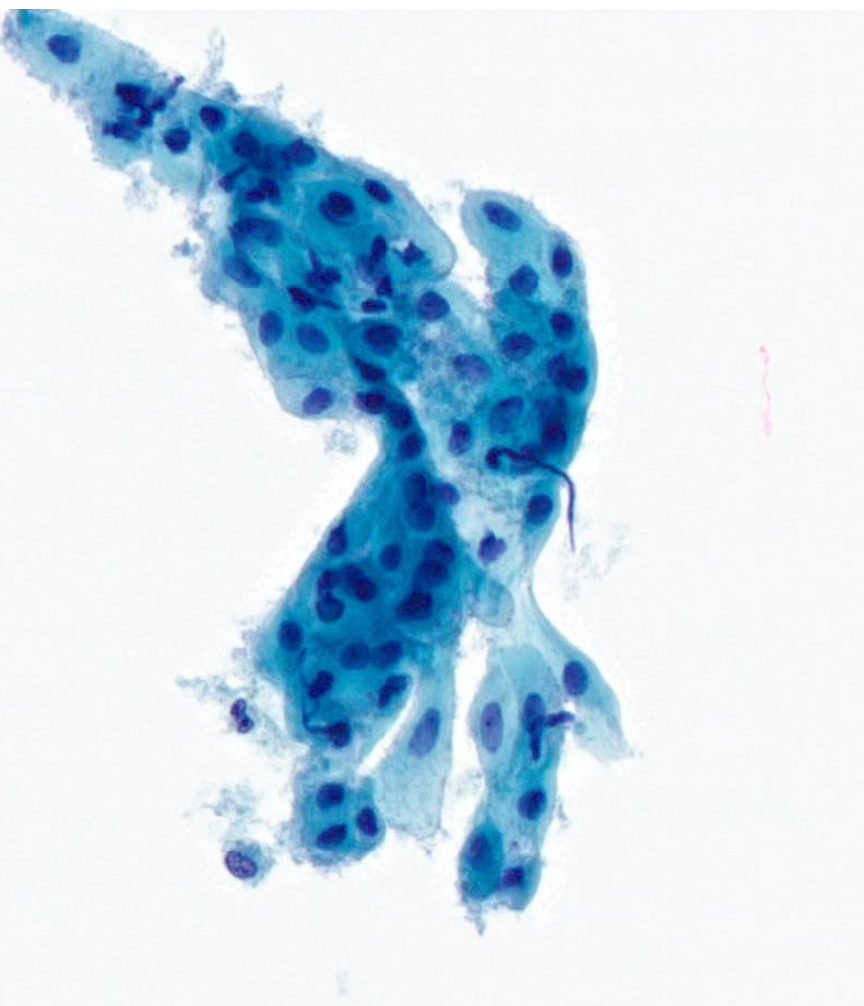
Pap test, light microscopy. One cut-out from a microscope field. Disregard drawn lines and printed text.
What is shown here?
Parabasal cell(s). Category: normal cellular component.